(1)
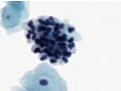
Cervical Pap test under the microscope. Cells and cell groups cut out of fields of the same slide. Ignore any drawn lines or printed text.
The finding here is neutrophil(s).
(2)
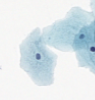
Read as superficial squamous cell(s).
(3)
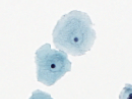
Seen here: superficial squamous cell(s) (category: normal cellular component).
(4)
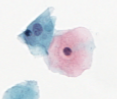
Read as superficial squamous cell(s).